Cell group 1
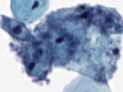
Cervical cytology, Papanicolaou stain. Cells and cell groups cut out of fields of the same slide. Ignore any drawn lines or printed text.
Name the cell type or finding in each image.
Gardnerella vaginalis (shift in flora suggestive of bacterial vaginosis). Category: organism.
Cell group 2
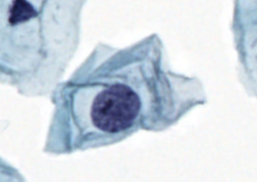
This shows low-grade squamous intraepithelial lesion (LSIL).